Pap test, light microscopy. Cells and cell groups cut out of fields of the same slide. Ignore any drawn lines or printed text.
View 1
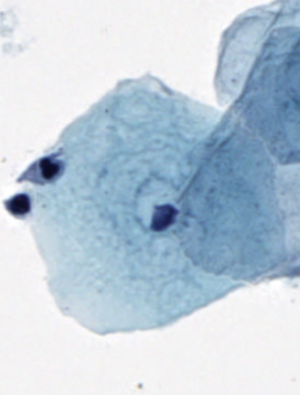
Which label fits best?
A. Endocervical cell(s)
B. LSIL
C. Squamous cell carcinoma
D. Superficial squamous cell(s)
D. Superficial squamous cell(s)
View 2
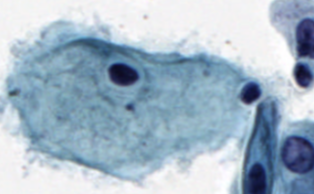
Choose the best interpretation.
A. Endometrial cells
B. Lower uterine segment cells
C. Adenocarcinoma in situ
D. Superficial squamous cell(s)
D. Superficial squamous cell(s)
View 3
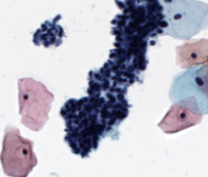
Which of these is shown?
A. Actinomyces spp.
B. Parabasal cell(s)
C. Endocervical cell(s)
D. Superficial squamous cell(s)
C. Endocervical cell(s)